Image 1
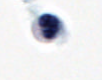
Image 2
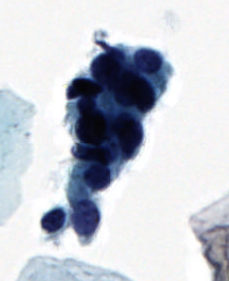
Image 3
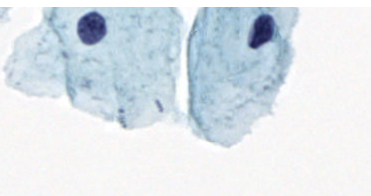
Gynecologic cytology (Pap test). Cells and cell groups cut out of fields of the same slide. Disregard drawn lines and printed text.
{"image_1": "neutrophil(s)", "image_2": "endocervical cell(s)", "image_3": "intermediate squamous cell(s)"}